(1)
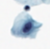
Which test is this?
Cervical cytology, Papanicolaou stain.
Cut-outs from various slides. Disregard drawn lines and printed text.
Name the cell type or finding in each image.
Seen here: squamous metaplasia (category: non-neoplastic finding).
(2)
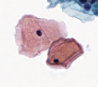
Read as superficial squamous cell(s).
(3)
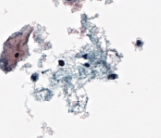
Seen here: fungal organisms morphologically consistent with Candida spp. (category: organism).
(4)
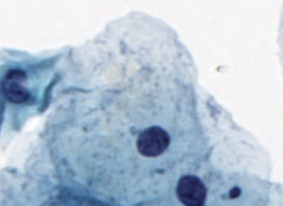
Interpretation: intermediate squamous cell(s).
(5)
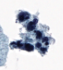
The finding here is ASC-US.
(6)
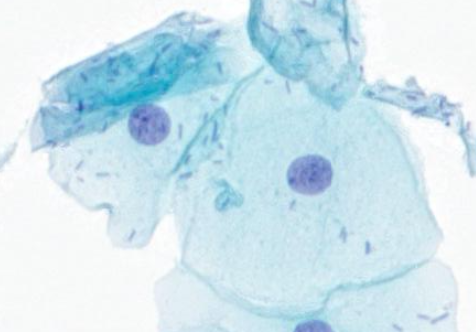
Intermediate squamous cell(s).
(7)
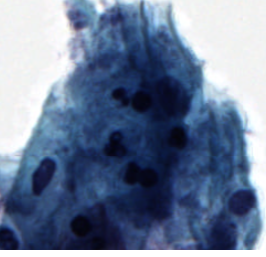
Interpretation: superficial squamous cell(s).
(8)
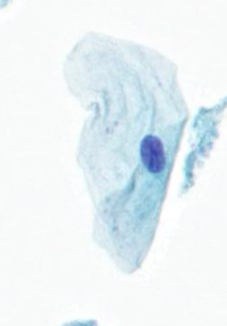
This shows intermediate squamous cell(s).